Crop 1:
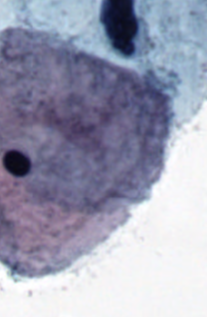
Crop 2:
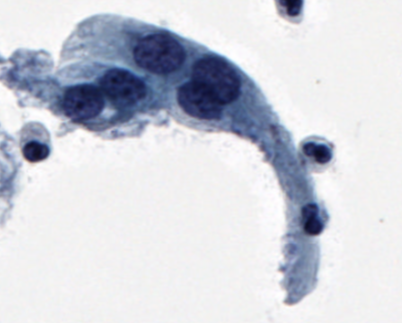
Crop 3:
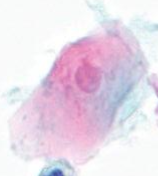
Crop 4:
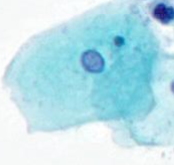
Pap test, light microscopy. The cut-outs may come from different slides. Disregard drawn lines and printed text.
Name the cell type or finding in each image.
Crop 1: superficial squamous cell(s)
Crop 2: atypical squamous cells, cannot exclude HSIL (ASC-H)
Crop 3: superficial squamous cell(s)
Crop 4: intermediate squamous cell(s)